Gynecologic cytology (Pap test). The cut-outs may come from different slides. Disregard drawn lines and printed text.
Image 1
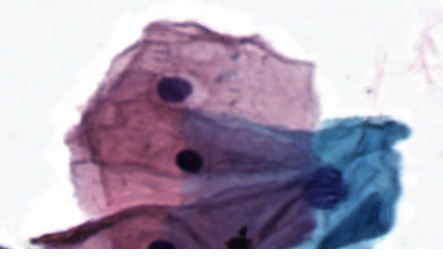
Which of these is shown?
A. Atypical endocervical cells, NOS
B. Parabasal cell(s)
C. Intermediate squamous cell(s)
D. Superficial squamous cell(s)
D. Superficial squamous cell(s)
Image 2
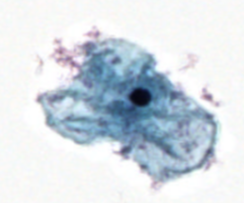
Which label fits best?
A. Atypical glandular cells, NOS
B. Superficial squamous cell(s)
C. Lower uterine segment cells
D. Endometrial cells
B. Superficial squamous cell(s)